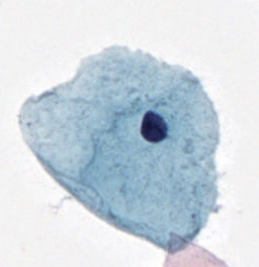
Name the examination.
Papanicolaou-stained cervical cytology.
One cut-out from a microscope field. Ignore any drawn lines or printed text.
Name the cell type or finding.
Superficial squamous cell(s). Category: normal cellular component.